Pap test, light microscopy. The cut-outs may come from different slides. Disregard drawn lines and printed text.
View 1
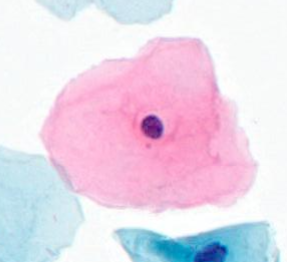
{"finding": "superficial squamous cell(s)", "category": "normal cellular component"}
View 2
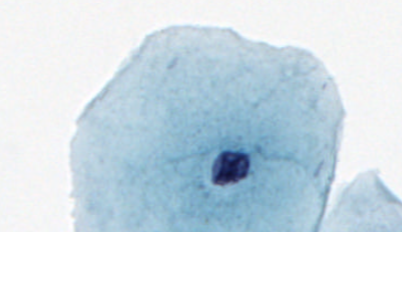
{"finding": "intermediate squamous cell(s)", "category": "normal cellular component"}
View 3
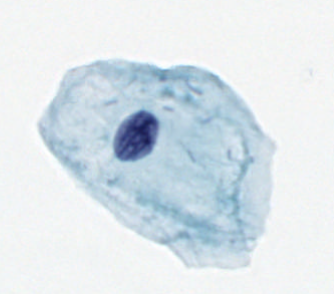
{"finding": "intermediate squamous cell(s)", "category": "normal cellular component"}